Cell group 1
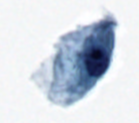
Papanicolaou-stained cervical cytology.
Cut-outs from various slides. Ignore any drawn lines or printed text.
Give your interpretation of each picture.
Seen here: intermediate squamous cell(s) (category: normal cellular component).
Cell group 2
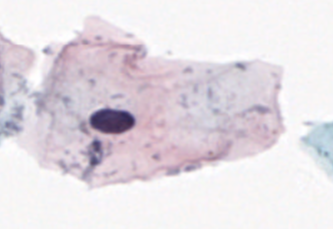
The finding here is superficial squamous cell(s).
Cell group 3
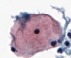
Superficial squamous cell(s).